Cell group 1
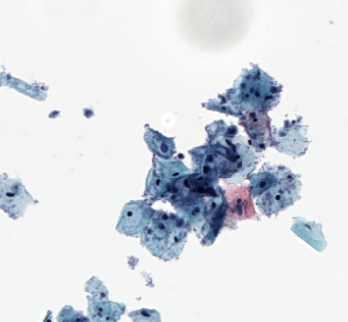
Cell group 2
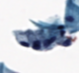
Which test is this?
Pap test, light microscopy.
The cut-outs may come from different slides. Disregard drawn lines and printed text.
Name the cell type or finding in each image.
Cell group 1: Gardnerella vaginalis (shift in flora suggestive of bacterial vaginosis)
Cell group 2: endocervical cell(s)